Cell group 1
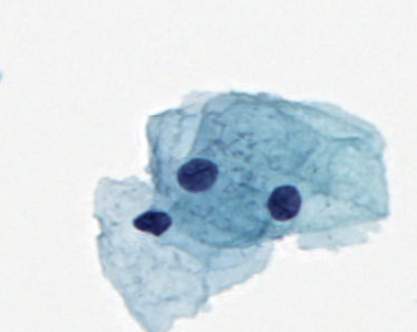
Pap test, light microscopy.
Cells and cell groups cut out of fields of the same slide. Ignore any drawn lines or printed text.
Intermediate squamous cell(s). Category: normal cellular component.
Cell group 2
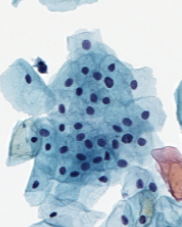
Seen here: intermediate squamous cell(s) (category: normal cellular component).
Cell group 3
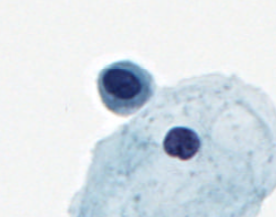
This shows parabasal cell(s).
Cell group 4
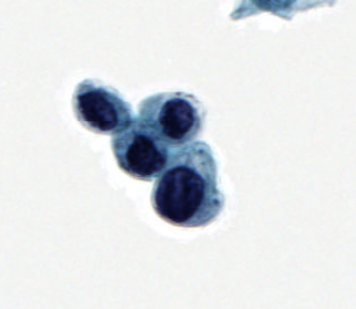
Atypical squamous cells, cannot exclude HSIL (ASC-H). Category: epithelial cell abnormality, squamous.